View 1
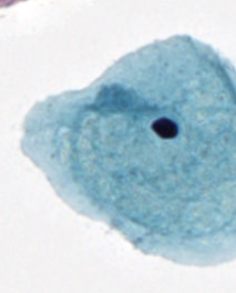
Gynecologic cytology (Pap test).
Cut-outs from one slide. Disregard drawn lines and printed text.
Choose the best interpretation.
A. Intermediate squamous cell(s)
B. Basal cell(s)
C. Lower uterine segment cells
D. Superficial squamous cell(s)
D. Superficial squamous cell(s)
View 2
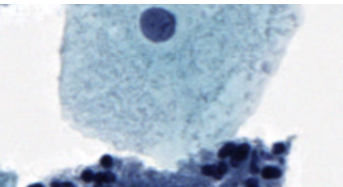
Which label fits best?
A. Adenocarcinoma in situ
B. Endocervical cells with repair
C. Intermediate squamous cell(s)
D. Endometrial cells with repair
C. Intermediate squamous cell(s)
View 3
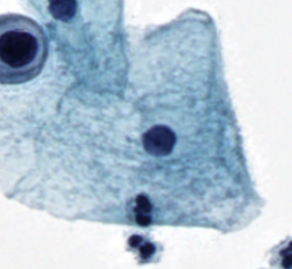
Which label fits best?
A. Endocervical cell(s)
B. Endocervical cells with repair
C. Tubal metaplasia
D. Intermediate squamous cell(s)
D. Intermediate squamous cell(s)